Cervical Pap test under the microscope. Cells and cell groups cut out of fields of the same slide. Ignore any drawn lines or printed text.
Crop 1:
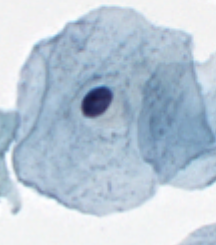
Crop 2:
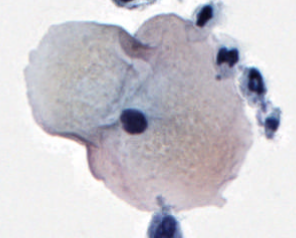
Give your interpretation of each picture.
Crop 1: intermediate squamous cell(s)
Crop 2: superficial squamous cell(s)